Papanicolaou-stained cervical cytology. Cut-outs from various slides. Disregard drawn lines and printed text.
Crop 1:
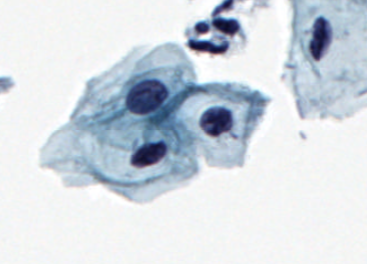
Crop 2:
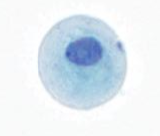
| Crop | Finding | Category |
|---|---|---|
| 1 | ASC-US | epithelial cell abnormality, squamous |
| 2 | parabasal cell(s) | normal cellular component |